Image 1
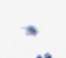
Papanicolaou-stained cervical cytology.
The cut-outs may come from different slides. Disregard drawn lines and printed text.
Finding: Trichomonas vaginalis
Category: organism
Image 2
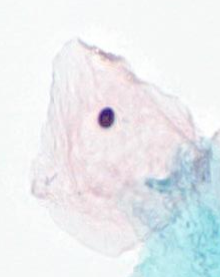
Finding: superficial squamous cell(s)
Category: normal cellular component
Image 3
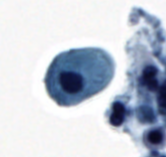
Finding: squamous metaplasia
Category: non-neoplastic finding
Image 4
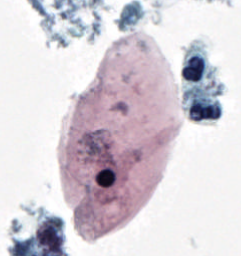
Finding: superficial squamous cell(s)
Category: normal cellular component